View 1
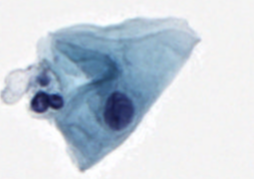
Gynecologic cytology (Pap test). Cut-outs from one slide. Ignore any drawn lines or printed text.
Read as intermediate squamous cell(s).
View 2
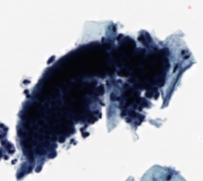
Read as endocervical cell(s).